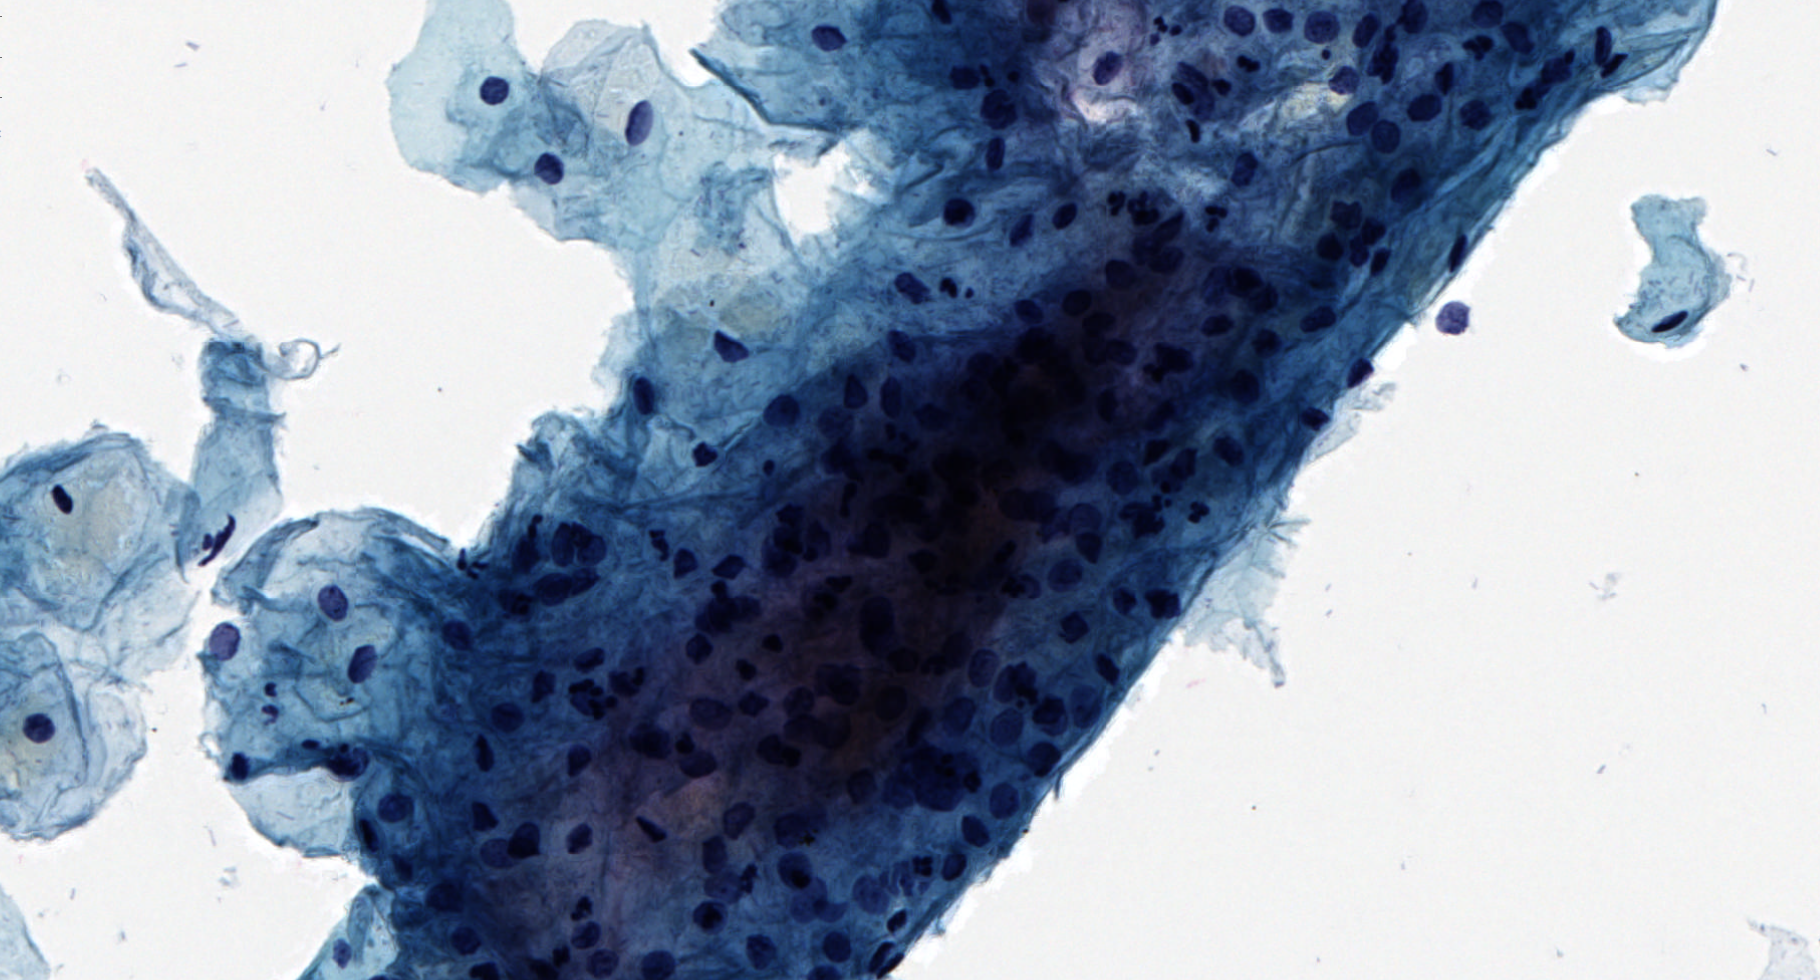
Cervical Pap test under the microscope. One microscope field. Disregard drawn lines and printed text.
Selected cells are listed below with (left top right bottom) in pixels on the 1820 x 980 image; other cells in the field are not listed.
1. Intermediate squamous cell(s): (175 483 550 869)
2. Intermediate squamous cell(s): (354 0 783 256)
3. Intermediate squamous cell(s): (360 0 578 191)
4. Lymphocyte(s): (1422 278 1479 369)
5. Intermediate squamous cell(s): (1584 183 1750 378)